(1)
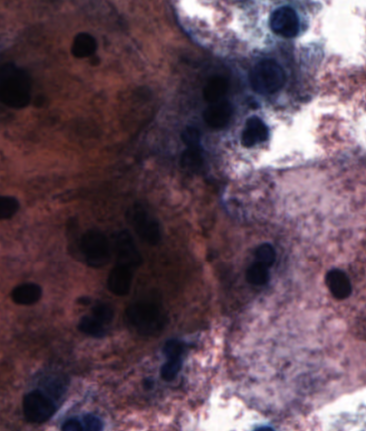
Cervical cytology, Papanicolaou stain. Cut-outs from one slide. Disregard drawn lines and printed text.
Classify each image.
This shows shift in flora suggestive of bacterial vaginosis.
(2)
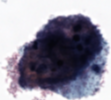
Seen here: shift in flora suggestive of bacterial vaginosis (category: organism).
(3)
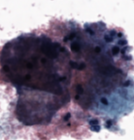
Shift in flora suggestive of bacterial vaginosis.